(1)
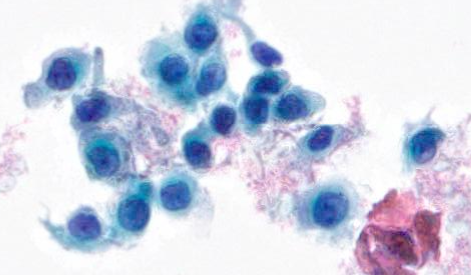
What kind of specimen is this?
Cervical Pap test under the microscope.
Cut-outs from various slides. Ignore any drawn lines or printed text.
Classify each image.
HSIL.
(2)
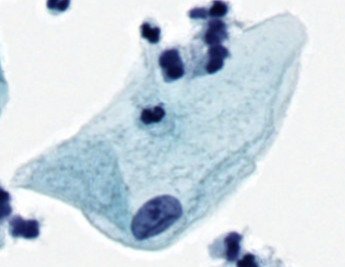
The finding here is intermediate squamous cell(s).
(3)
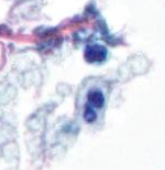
Read as polymorphonuclear neutrophil(s).
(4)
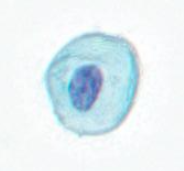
Read as squamous metaplasia.
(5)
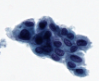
Seen here: HSIL (category: epithelial cell abnormality, squamous).
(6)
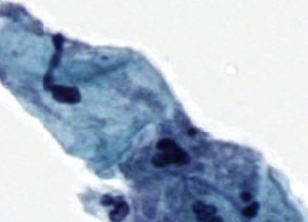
Superficial squamous cell(s). Category: normal cellular component.